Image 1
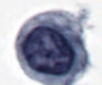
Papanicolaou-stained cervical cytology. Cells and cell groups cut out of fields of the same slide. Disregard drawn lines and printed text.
Finding: high-grade squamous intraepithelial lesion (HSIL)
Category: epithelial cell abnormality, squamous
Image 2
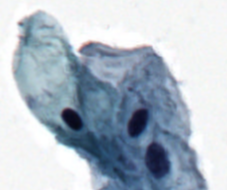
Finding: intermediate squamous cell(s)
Category: normal cellular component
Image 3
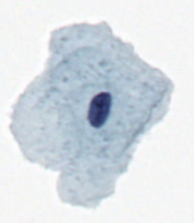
Finding: intermediate squamous cell(s)
Category: normal cellular component
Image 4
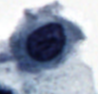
Finding: high-grade squamous intraepithelial lesion (HSIL)
Category: epithelial cell abnormality, squamous
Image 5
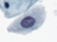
Finding: parabasal cell(s)
Category: normal cellular component
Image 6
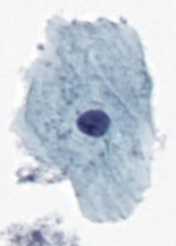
Finding: intermediate squamous cell(s)
Category: normal cellular component